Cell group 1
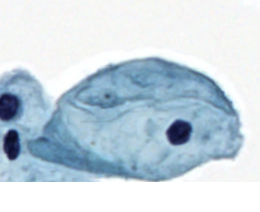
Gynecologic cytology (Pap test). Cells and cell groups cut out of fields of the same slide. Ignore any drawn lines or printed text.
Read as superficial squamous cell(s).
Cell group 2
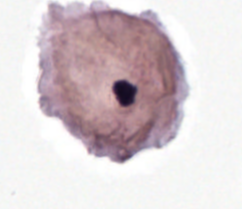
The finding here is superficial squamous cell(s).
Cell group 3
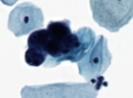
Atypical glandular cells, favor neoplastic (AGC-FN). Category: epithelial cell abnormality, glandular.
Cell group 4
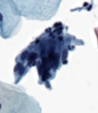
Atypical glandular cells, favor neoplastic (AGC-FN).
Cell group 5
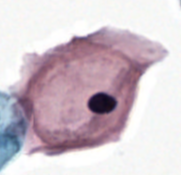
The finding here is superficial squamous cell(s).
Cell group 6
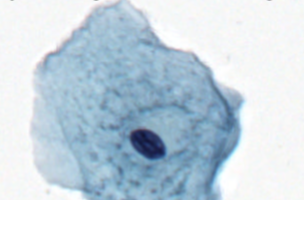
Read as intermediate squamous cell(s).